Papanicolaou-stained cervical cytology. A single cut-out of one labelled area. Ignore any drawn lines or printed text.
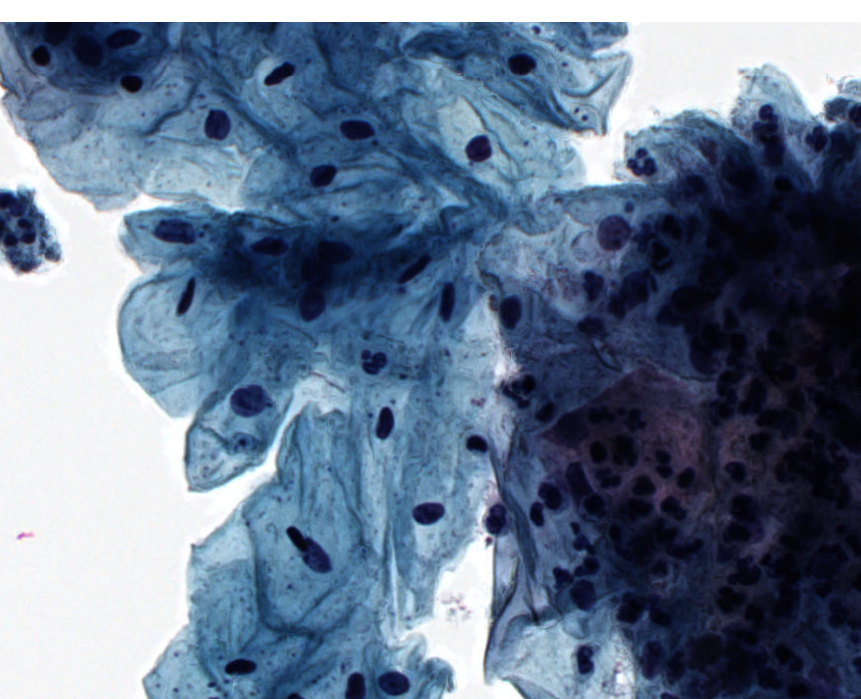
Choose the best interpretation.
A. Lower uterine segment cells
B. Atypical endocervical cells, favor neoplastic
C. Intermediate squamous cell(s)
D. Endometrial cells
C. Intermediate squamous cell(s)